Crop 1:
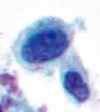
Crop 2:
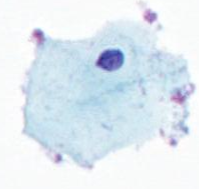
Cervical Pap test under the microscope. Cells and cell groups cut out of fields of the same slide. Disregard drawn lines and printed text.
{"crop_1": "ASC-H", "crop_2": "intermediate squamous cell(s)"}